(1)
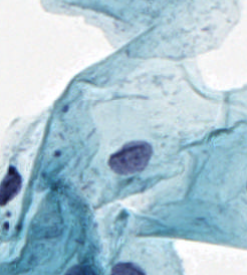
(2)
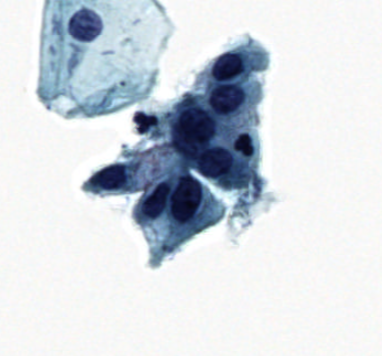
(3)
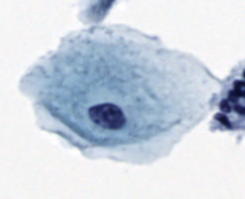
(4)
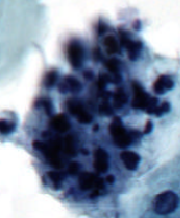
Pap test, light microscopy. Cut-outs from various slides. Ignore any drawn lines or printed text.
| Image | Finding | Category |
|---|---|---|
| 1 | intermediate squamous cell(s) | normal cellular component |
| 2 | atypical squamous cells, cannot exclude HSIL (ASC-H) | epithelial cell abnormality, squamous |
| 3 | intermediate squamous cell(s) | normal cellular component |
| 4 | polymorphonuclear neutrophil(s) | - |